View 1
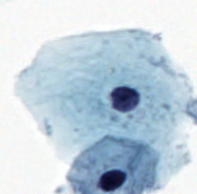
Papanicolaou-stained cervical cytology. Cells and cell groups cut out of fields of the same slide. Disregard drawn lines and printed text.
Seen here: intermediate squamous cell(s) (category: normal cellular component).
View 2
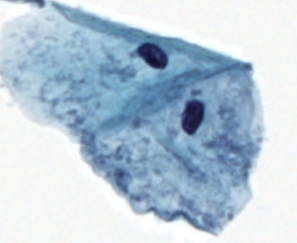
Intermediate squamous cell(s). Category: normal cellular component.
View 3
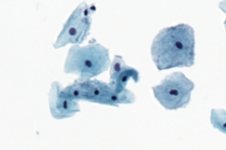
Seen here: intermediate squamous cell(s) (category: normal cellular component).
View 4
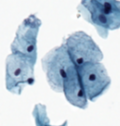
Read as intermediate squamous cell(s).
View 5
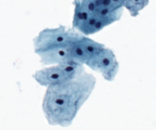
Interpretation: superficial squamous cell(s).